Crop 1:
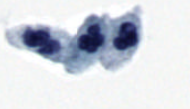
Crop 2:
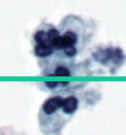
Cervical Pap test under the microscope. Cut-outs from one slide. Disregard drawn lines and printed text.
Crop 1: neutrophil(s)
Crop 2: neutrophil(s)